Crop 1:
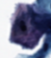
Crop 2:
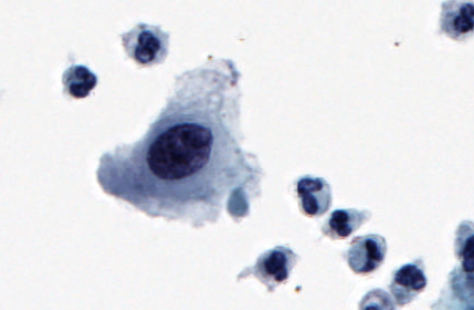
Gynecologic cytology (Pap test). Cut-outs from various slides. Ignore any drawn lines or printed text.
Crop 1: Gardnerella vaginalis (shift in flora suggestive of bacterial vaginosis)
Crop 2: LSIL